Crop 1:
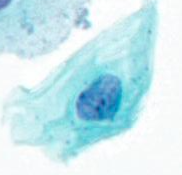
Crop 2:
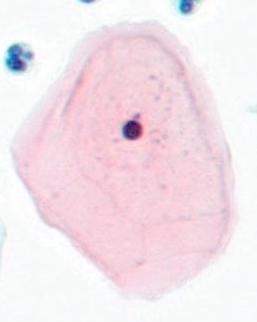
Cervical cytology, Papanicolaou stain.
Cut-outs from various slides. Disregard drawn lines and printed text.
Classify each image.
Crop 1: squamous cell(s) with repair
Crop 2: superficial squamous cell(s)